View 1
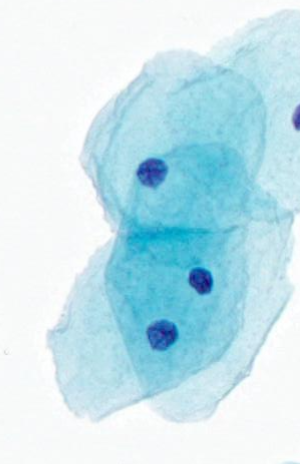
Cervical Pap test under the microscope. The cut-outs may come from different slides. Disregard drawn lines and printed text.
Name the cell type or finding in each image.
Interpretation: intermediate squamous cell(s).
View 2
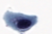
The finding here is ASC-H.
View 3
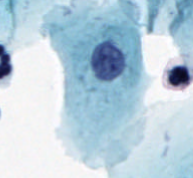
Intermediate squamous cell(s).
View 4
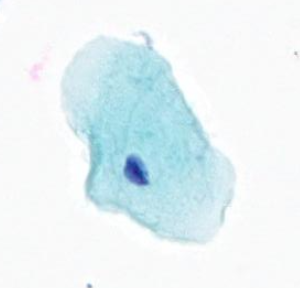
Read as superficial squamous cell(s).
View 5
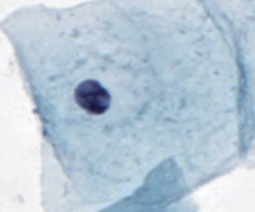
Intermediate squamous cell(s).
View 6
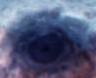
ASC-US. Category: epithelial cell abnormality, squamous.